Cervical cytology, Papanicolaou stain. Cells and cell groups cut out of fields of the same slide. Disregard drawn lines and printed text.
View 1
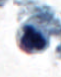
Interpretation: neutrophil(s).
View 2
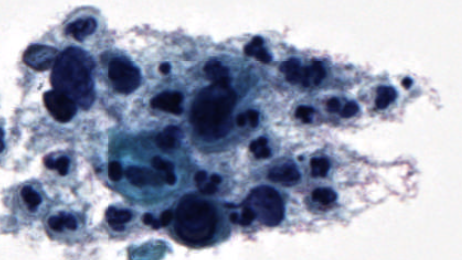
The finding here is ASC-H.
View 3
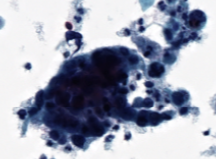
Interpretation: ASC-H.
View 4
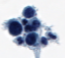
Interpretation: ASC-H.
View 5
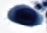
ASC-H. Category: epithelial cell abnormality, squamous.
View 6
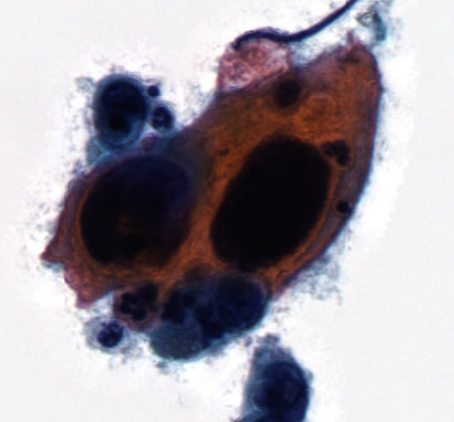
High-grade squamous intraepithelial lesion (HSIL). Category: epithelial cell abnormality, squamous.